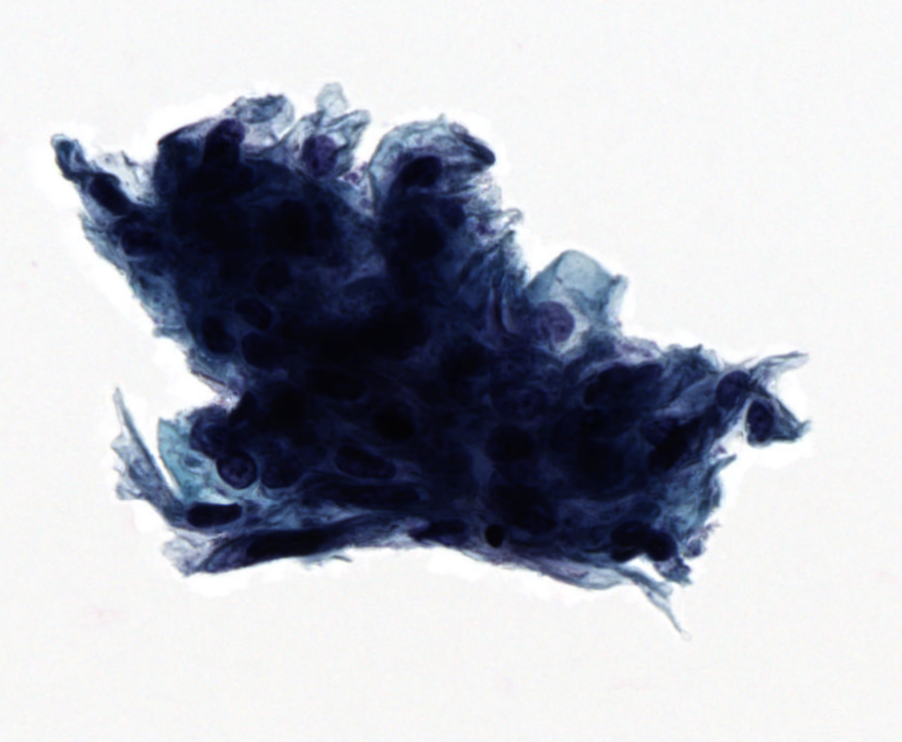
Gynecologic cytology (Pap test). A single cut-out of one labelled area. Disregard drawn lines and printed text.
Low-grade squamous intraepithelial lesion (LSIL).